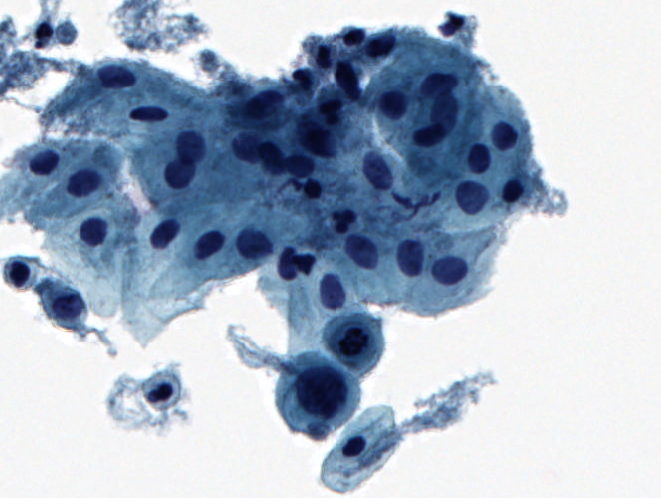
Papanicolaou-stained cervical cytology.
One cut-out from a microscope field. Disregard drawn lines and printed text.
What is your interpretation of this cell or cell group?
This shows high-grade squamous intraepithelial lesion (HSIL).